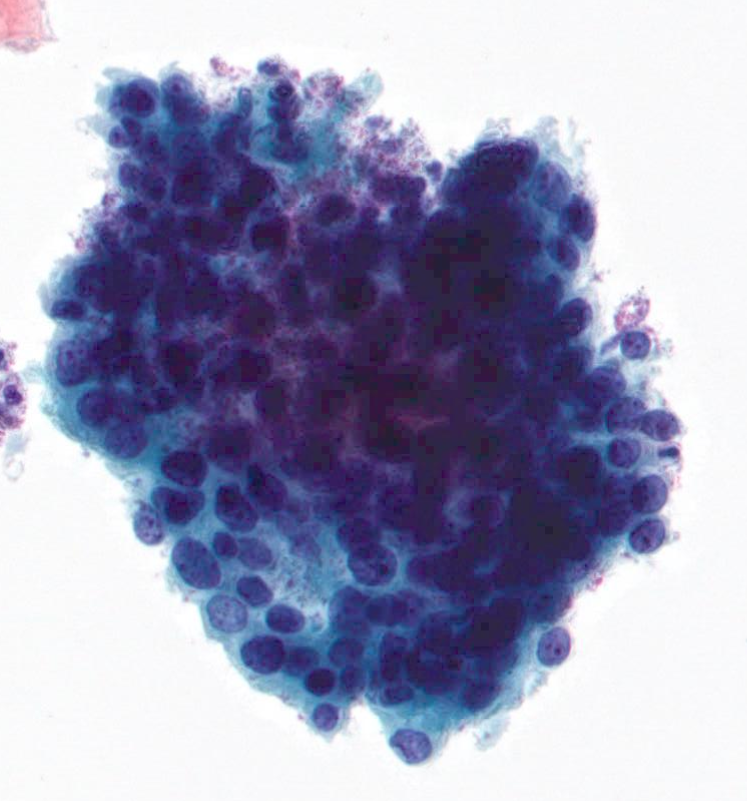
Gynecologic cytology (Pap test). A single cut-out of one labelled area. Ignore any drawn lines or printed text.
Finding: endocervical glandular cell(s)
Category: normal cellular component